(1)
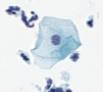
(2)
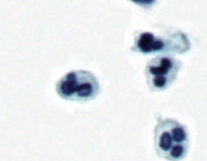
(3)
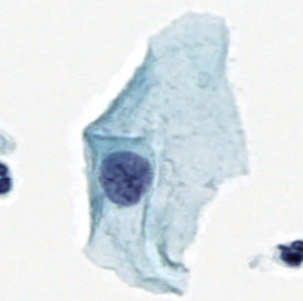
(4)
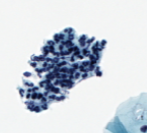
Gynecologic cytology (Pap test).
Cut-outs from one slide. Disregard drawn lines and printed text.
Image 1: intermediate squamous cell(s)
Image 2: polymorphonuclear neutrophil(s)
Image 3: intermediate squamous cell(s)
Image 4: polymorphonuclear neutrophil(s)